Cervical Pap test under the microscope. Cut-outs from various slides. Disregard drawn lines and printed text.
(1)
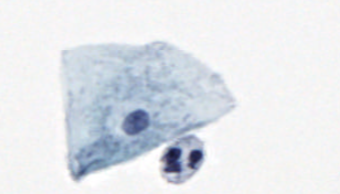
This shows intermediate squamous cell(s).
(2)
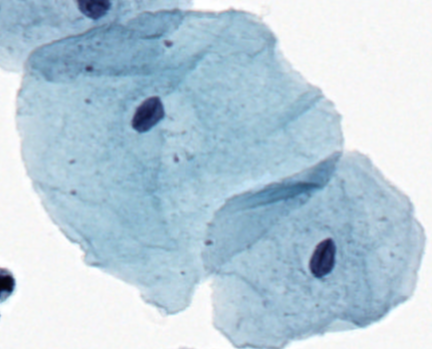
Intermediate squamous cell(s).
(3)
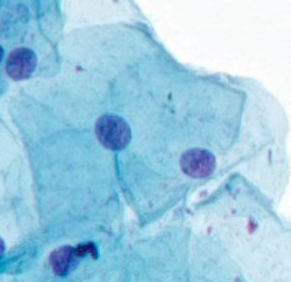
Intermediate squamous cell(s).
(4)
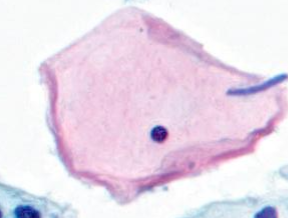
This shows superficial squamous cell(s).
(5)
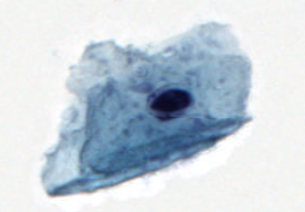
Interpretation: intermediate squamous cell(s).
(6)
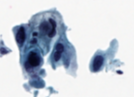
The finding here is atypical squamous cells, cannot exclude HSIL (ASC-H).
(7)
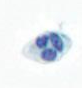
Polymorphonuclear neutrophil(s).
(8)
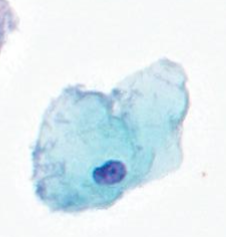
The finding here is intermediate squamous cell(s).